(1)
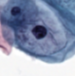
Papanicolaou-stained cervical cytology.
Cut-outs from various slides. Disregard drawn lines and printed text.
This shows ASC-US.
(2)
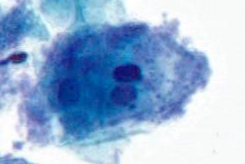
The finding here is Gardnerella vaginalis (shift in flora suggestive of bacterial vaginosis).
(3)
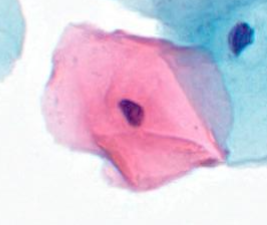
Interpretation: superficial squamous cell(s).